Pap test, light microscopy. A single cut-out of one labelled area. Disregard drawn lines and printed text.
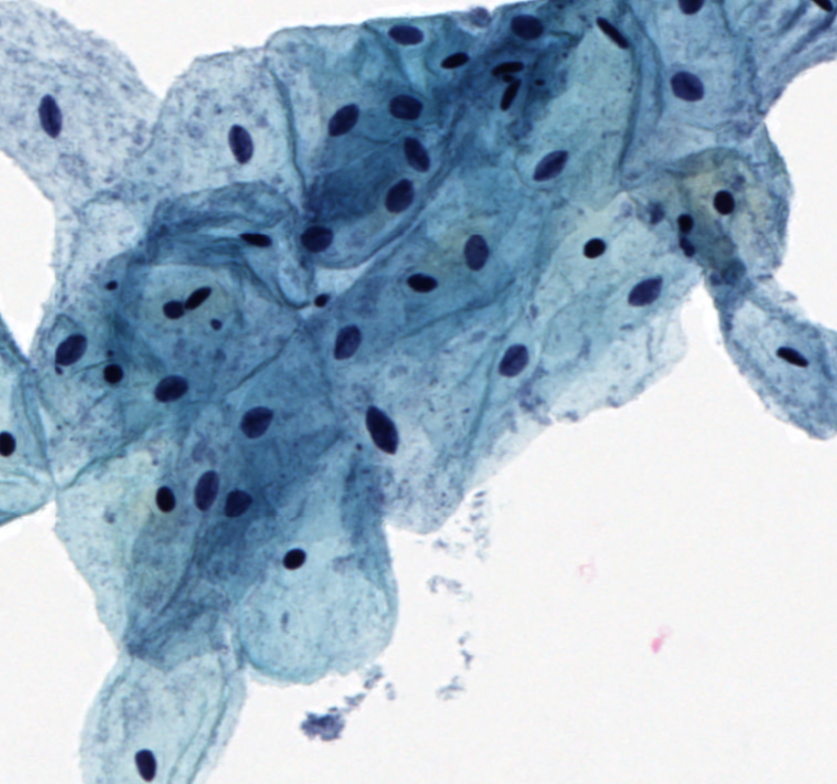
Superficial squamous cell(s).